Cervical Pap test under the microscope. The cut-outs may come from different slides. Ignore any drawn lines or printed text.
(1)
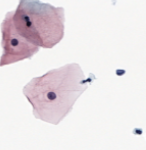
Finding: superficial squamous cell(s)
Category: normal cellular component
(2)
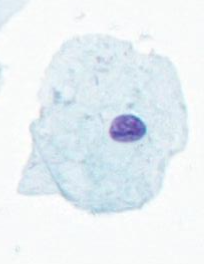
Finding: intermediate squamous cell(s)
Category: normal cellular component
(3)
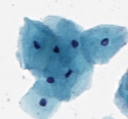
Finding: intermediate squamous cell(s)
Category: normal cellular component
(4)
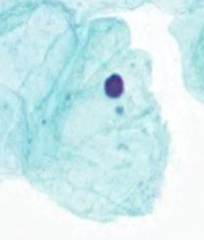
Finding: superficial squamous cell(s)
Category: normal cellular component
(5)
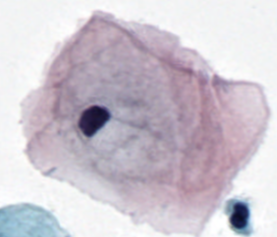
Finding: superficial squamous cell(s)
Category: normal cellular component
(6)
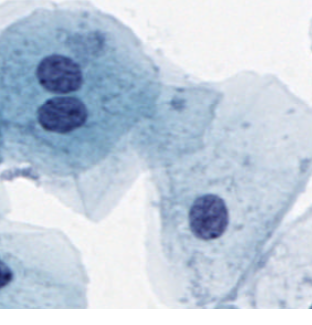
Finding: intermediate squamous cell(s)
Category: normal cellular component
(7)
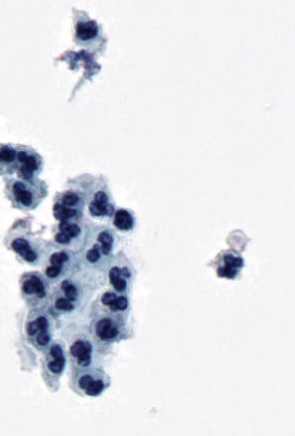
Finding: neutrophil(s)
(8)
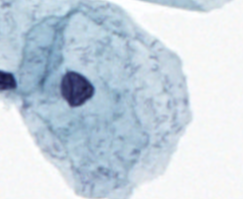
Finding: intermediate squamous cell(s)
Category: normal cellular component